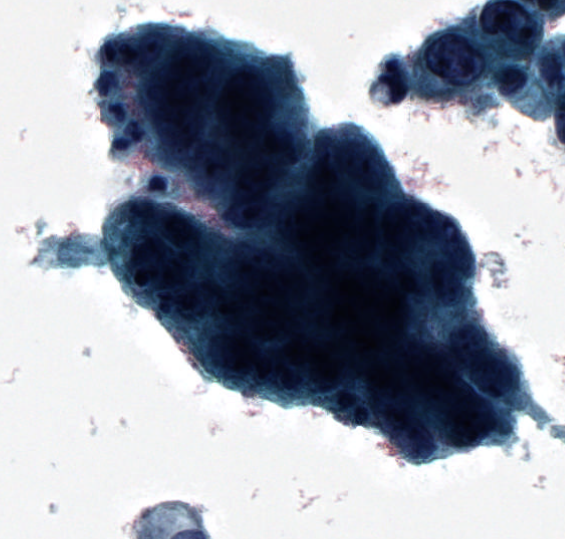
Pap test, light microscopy.
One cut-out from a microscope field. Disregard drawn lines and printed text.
HSIL. Category: epithelial cell abnormality, squamous.